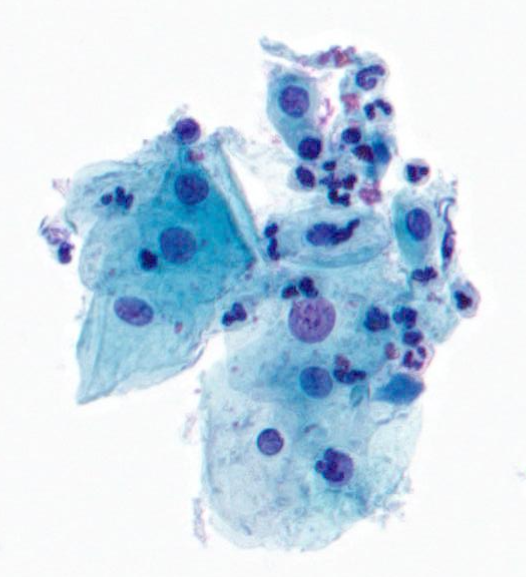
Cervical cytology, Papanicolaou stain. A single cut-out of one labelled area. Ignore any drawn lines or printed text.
Finding: atypical squamous cells of undetermined significance (ASC-US)
Category: epithelial cell abnormality, squamous